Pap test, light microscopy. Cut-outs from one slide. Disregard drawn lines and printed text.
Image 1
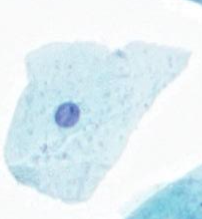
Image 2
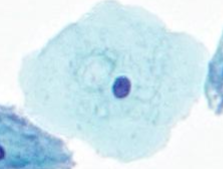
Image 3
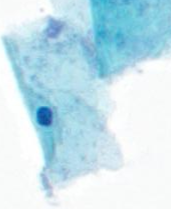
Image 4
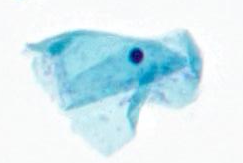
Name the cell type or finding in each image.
Image 1: intermediate squamous cell(s)
Image 2: intermediate squamous cell(s)
Image 3: intermediate squamous cell(s)
Image 4: intermediate squamous cell(s)